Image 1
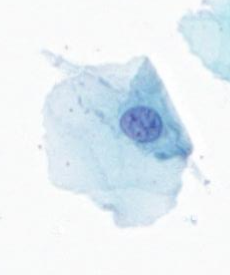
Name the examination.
Cervical Pap test under the microscope.
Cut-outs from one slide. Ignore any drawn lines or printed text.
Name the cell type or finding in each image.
Read as intermediate squamous cell(s).
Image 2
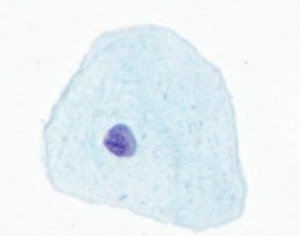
The finding here is intermediate squamous cell(s).
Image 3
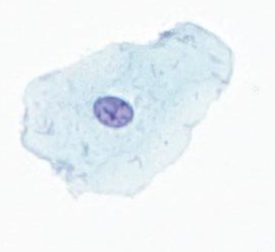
Seen here: intermediate squamous cell(s) (category: normal cellular component).
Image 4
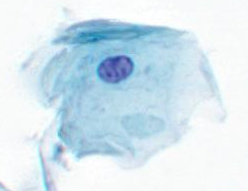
Read as intermediate squamous cell(s).